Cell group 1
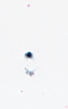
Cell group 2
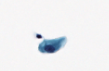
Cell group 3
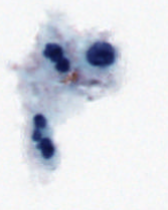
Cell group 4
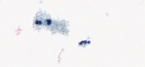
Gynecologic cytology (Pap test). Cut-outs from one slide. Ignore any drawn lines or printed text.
Cell group 1: neutrophil(s)
Cell group 2: squamous metaplasia
Cell group 3: neutrophil(s)
Cell group 4: neutrophil(s)